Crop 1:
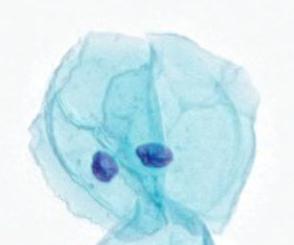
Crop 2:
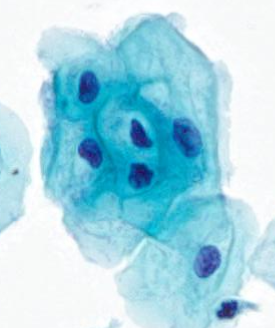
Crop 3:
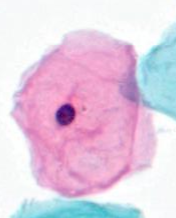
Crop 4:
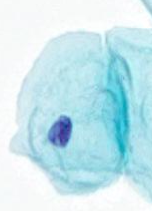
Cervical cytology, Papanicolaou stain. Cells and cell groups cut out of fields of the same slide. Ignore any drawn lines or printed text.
Crop 1: intermediate squamous cell(s)
Crop 2: intermediate squamous cell(s)
Crop 3: superficial squamous cell(s)
Crop 4: intermediate squamous cell(s)